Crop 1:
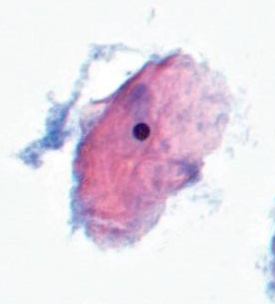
Gynecologic cytology (Pap test).
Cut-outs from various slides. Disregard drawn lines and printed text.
The finding here is superficial squamous cell(s).
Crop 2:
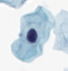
Read as atypical squamous cells of undetermined significance (ASC-US).
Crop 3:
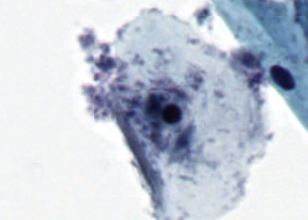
Read as Gardnerella vaginalis (shift in flora suggestive of bacterial vaginosis).